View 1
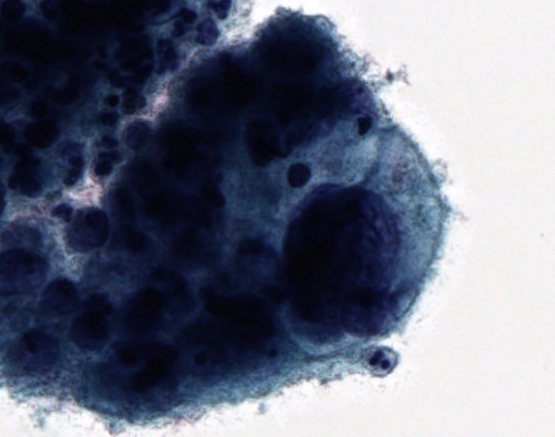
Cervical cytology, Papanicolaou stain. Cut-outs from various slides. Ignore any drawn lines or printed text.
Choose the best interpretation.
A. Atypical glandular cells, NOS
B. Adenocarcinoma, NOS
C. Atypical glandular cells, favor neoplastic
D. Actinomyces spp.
A. Atypical glandular cells, NOS
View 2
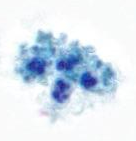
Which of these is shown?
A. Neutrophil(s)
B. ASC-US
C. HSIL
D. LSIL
A. Neutrophil(s)